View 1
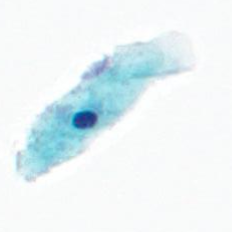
Cervical Pap test under the microscope.
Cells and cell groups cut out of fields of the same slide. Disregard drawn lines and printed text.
This shows intermediate squamous cell(s).
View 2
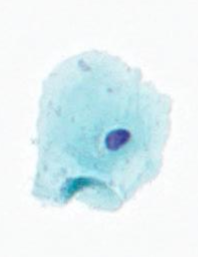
Seen here: intermediate squamous cell(s) (category: normal cellular component).